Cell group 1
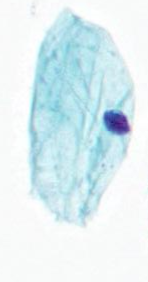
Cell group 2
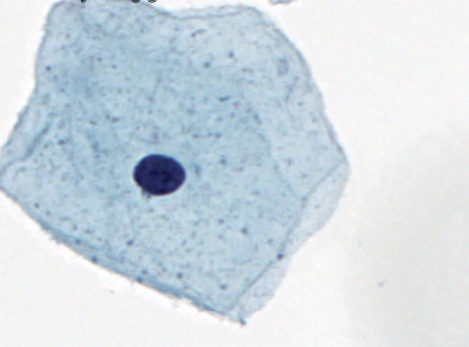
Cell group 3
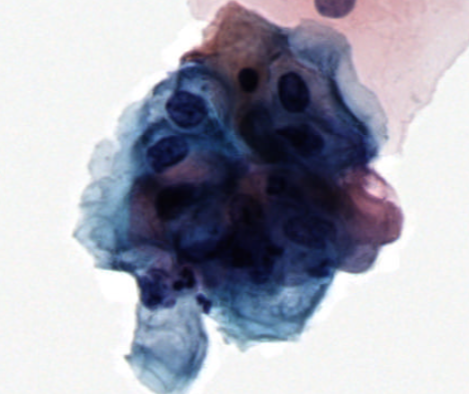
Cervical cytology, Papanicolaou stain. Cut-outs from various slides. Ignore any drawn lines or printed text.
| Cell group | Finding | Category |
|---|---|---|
| 1 | superficial squamous cell(s) | normal cellular component |
| 2 | intermediate squamous cell(s) | normal cellular component |
| 3 | low-grade squamous intraepithelial lesion (LSIL) | epithelial cell abnormality, squamous |